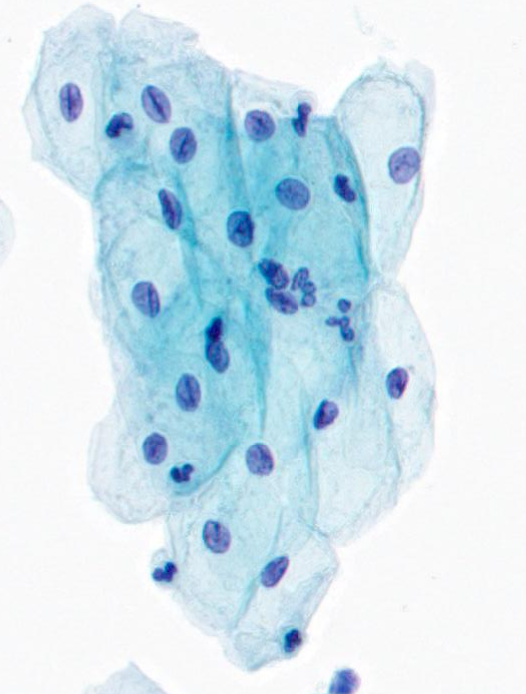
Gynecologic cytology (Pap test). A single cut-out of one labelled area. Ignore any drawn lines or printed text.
Read as intermediate squamous cell(s).